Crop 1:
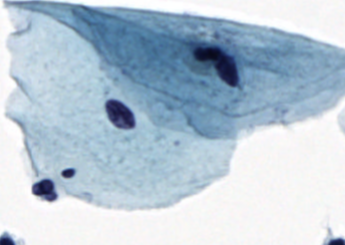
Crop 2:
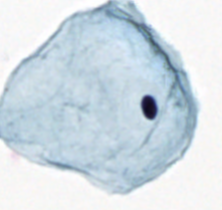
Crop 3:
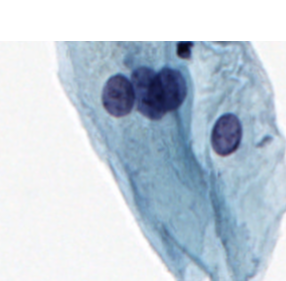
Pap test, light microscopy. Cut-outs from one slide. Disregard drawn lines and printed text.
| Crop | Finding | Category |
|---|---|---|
| 1 | intermediate squamous cell(s) | normal cellular component |
| 2 | superficial squamous cell(s) | normal cellular component |
| 3 | intermediate squamous cell(s) | normal cellular component |